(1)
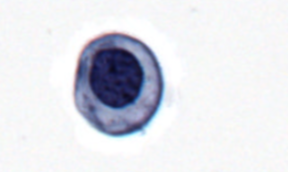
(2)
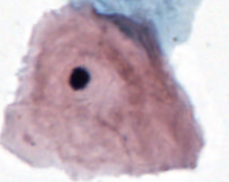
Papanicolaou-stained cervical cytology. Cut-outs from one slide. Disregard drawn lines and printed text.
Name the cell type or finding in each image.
Image 1: atypical squamous cells, cannot exclude HSIL (ASC-H)
Image 2: superficial squamous cell(s)